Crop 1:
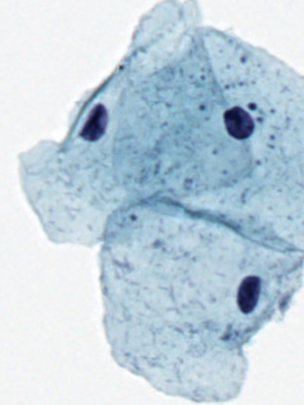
Gynecologic cytology (Pap test).
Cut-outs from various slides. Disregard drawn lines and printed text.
The finding here is intermediate squamous cell(s).
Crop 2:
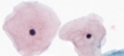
Superficial squamous cell(s). Category: normal cellular component.
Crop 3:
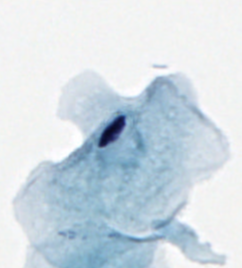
The finding here is superficial squamous cell(s).